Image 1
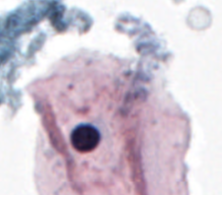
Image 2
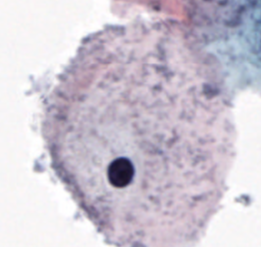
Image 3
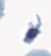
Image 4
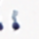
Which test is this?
Papanicolaou-stained cervical cytology.
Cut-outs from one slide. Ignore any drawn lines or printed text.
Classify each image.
Image 1: superficial squamous cell(s)
Image 2: superficial squamous cell(s)
Image 3: endocervical cell(s)
Image 4: endocervical cell(s)